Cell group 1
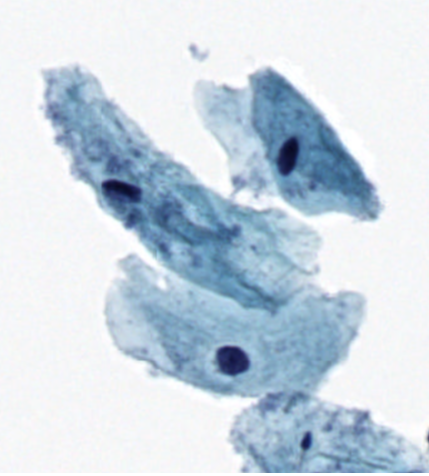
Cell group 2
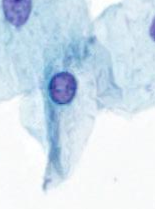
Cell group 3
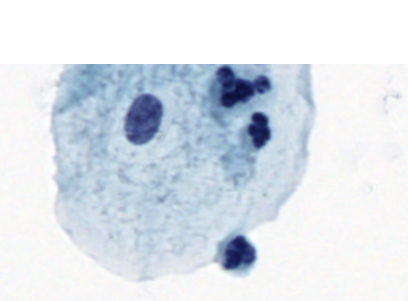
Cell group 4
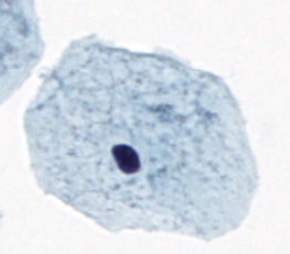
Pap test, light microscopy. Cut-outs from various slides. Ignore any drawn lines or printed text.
Cell group 1: superficial squamous cell(s)
Cell group 2: atypical squamous cells of undetermined significance (ASC-US)
Cell group 3: intermediate squamous cell(s)
Cell group 4: superficial squamous cell(s)